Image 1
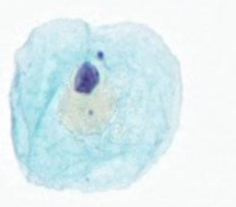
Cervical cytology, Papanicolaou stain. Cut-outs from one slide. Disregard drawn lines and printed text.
Seen here: intermediate squamous cell(s) (category: normal cellular component).
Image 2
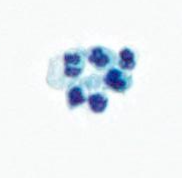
Read as neutrophil(s).
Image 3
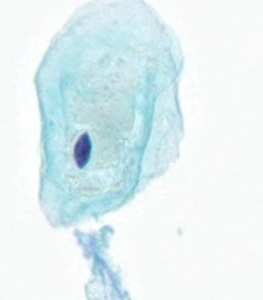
Interpretation: superficial squamous cell(s).
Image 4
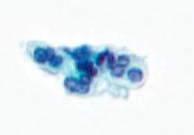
Neutrophil(s).
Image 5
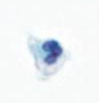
This shows neutrophil(s).